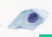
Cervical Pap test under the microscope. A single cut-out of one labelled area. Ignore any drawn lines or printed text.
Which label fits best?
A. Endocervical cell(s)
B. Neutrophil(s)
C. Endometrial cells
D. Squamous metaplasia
D. Squamous metaplasia